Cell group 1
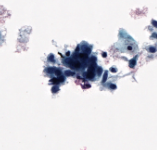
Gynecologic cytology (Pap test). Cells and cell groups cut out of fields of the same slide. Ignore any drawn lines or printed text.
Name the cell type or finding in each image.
Read as squamous cell carcinoma.
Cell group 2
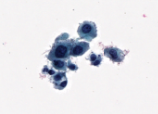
This shows squamous cell carcinoma.
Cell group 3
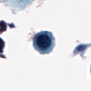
Interpretation: HSIL.
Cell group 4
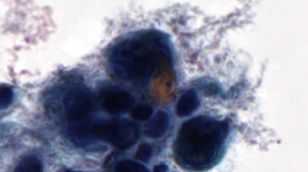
Squamous cell carcinoma.
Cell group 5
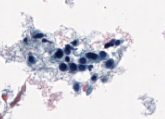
Read as HSIL.
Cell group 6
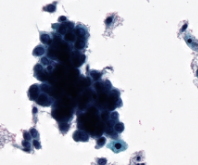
Squamous cell carcinoma.
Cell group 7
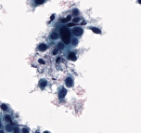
Read as squamous cell carcinoma.
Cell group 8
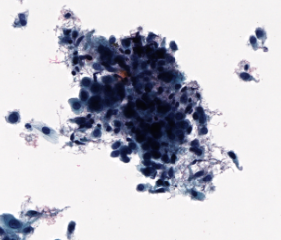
Seen here: squamous cell carcinoma (category: epithelial cell abnormality, squamous).